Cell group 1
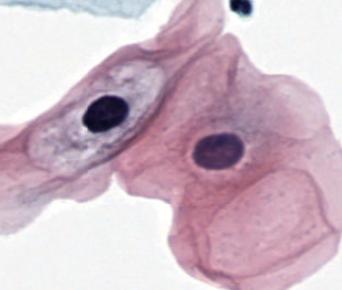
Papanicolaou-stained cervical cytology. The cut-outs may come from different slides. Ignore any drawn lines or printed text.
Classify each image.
Atypical squamous cells of undetermined significance (ASC-US). Category: epithelial cell abnormality, squamous.
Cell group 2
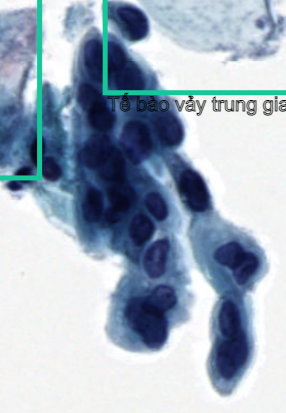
Seen here: high-grade squamous intraepithelial lesion (HSIL) (category: epithelial cell abnormality, squamous).
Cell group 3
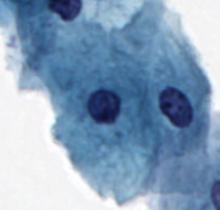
Intermediate squamous cell(s).
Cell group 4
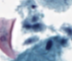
Trichomonas vaginalis. Category: organism.